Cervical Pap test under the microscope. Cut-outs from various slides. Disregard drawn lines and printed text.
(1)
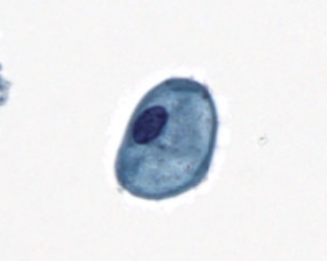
Seen here: squamous metaplasia (category: non-neoplastic finding).
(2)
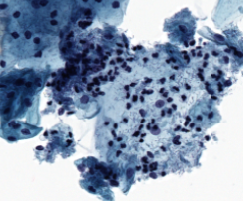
Read as polymorphonuclear neutrophil(s).
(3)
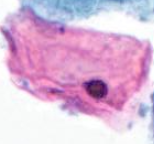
The finding here is superficial squamous cell(s).